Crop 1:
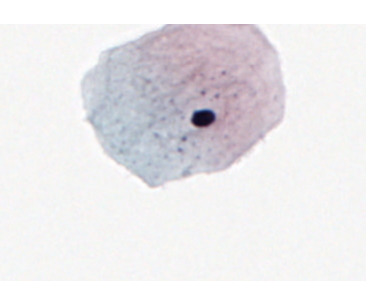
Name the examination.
Cervical cytology, Papanicolaou stain.
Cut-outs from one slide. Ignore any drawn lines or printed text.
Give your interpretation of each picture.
Read as superficial squamous cell(s).
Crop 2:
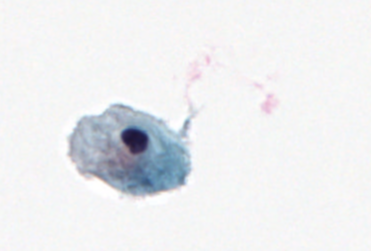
Read as intermediate squamous cell(s).
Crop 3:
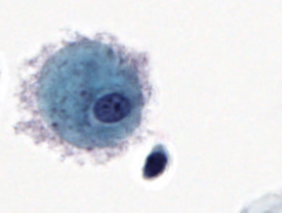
The finding here is parabasal cell(s).
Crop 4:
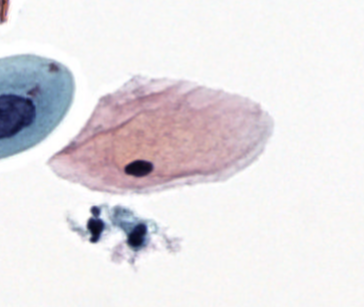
Superficial squamous cell(s).